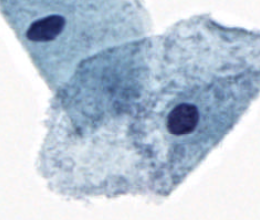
Pap test, light microscopy.
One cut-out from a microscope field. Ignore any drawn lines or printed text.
{"finding": "Gardnerella vaginalis", "category": "organism"}